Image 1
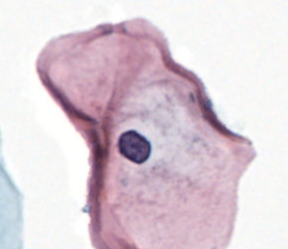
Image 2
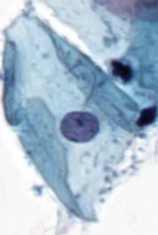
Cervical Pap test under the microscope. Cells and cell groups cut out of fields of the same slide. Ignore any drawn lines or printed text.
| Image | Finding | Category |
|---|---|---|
| 1 | superficial squamous cell(s) | normal cellular component |
| 2 | intermediate squamous cell(s) | normal cellular component |